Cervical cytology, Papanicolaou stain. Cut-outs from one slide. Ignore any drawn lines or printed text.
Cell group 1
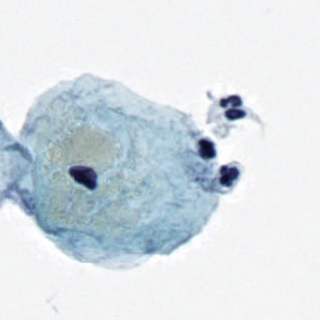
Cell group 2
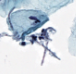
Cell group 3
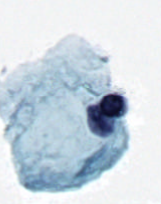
{"cell_group_1": "superficial squamous cell(s)", "cell_group_2": "Candida spp.", "cell_group_3": "intermediate squamous cell(s)"}